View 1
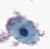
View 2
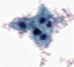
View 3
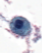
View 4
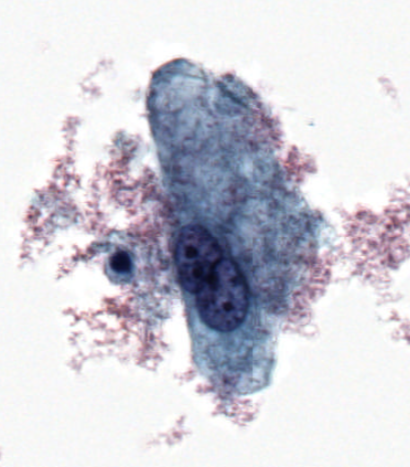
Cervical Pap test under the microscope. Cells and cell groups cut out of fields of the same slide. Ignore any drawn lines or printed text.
View 1: squamous metaplasia
View 2: squamous metaplasia
View 3: squamous metaplasia
View 4: squamous cell(s) with repair